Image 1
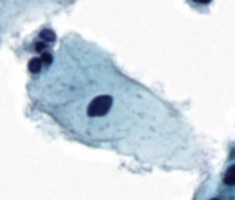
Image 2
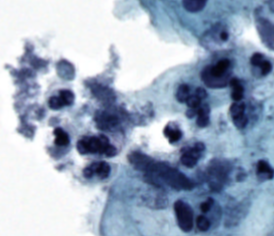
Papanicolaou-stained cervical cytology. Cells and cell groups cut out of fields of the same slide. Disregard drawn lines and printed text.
Image 1: intermediate squamous cell(s)
Image 2: neutrophil(s)